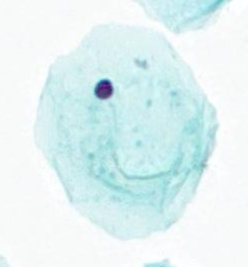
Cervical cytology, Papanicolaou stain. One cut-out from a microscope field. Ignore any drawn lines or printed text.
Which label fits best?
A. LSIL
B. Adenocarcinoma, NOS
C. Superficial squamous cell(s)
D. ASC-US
C. Superficial squamous cell(s)